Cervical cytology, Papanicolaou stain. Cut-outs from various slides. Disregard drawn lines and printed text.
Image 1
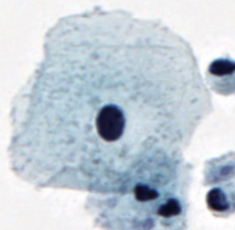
{"finding": "superficial squamous cell(s)", "category": "normal cellular component"}
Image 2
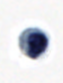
{"finding": "lymphocyte(s)"}